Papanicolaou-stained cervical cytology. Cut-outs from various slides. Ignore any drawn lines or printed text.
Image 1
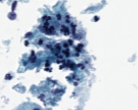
{"finding": "neutrophil(s)"}
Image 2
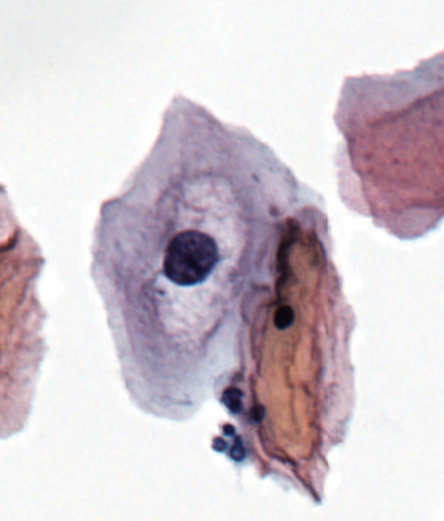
{"finding": "LSIL", "category": "epithelial cell abnormality, squamous"}
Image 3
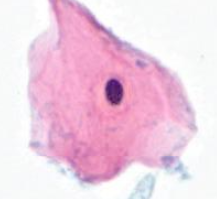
{"finding": "superficial squamous cell(s)", "category": "normal cellular component"}